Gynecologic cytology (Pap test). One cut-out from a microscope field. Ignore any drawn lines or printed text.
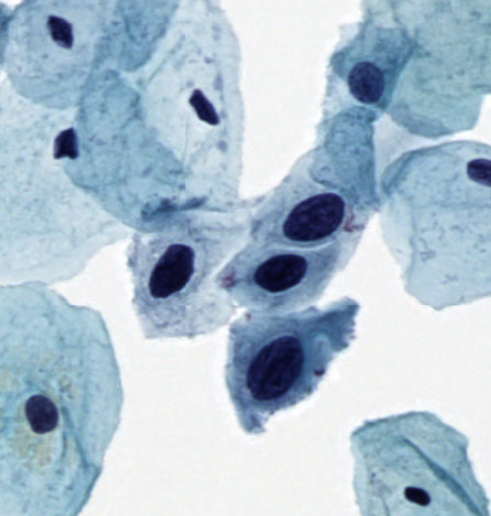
Interpretation: ASC-H.